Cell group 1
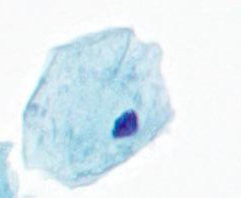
Cervical cytology, Papanicolaou stain.
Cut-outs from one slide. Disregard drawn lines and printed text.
Intermediate squamous cell(s). Category: normal cellular component.
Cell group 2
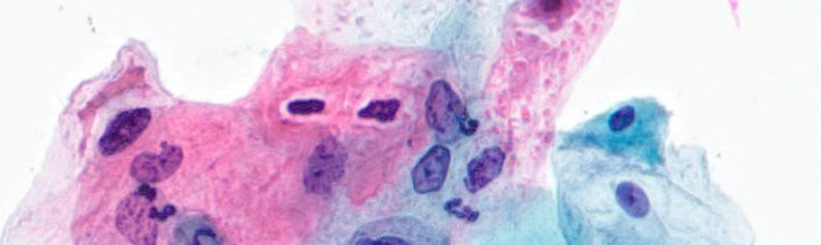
Low-grade squamous intraepithelial lesion (LSIL). Category: epithelial cell abnormality, squamous.
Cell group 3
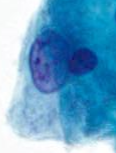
Read as atypical squamous cells of undetermined significance (ASC-US).
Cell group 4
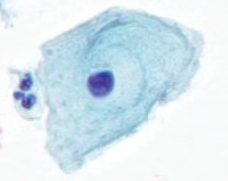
Seen here: intermediate squamous cell(s) (category: normal cellular component).
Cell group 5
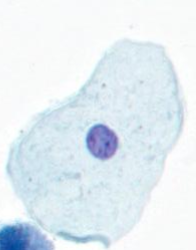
Seen here: intermediate squamous cell(s) (category: normal cellular component).
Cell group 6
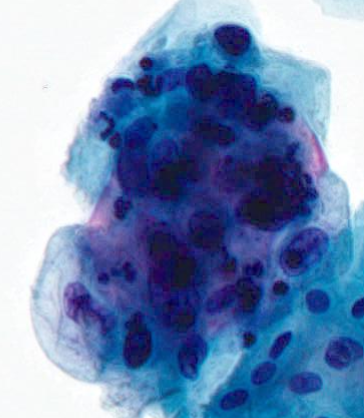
Low-grade squamous intraepithelial lesion (LSIL). Category: epithelial cell abnormality, squamous.
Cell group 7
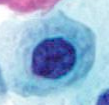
Interpretation: ASC-H.
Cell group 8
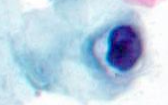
ASC-H. Category: epithelial cell abnormality, squamous.